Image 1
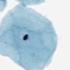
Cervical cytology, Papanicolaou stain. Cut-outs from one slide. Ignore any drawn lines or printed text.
{"finding": "superficial squamous cell(s)", "category": "normal cellular component"}
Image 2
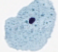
{"finding": "superficial squamous cell(s)", "category": "normal cellular component"}
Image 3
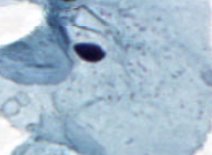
{"finding": "superficial squamous cell(s)", "category": "normal cellular component"}
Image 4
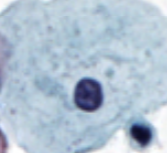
{"finding": "intermediate squamous cell(s)", "category": "normal cellular component"}